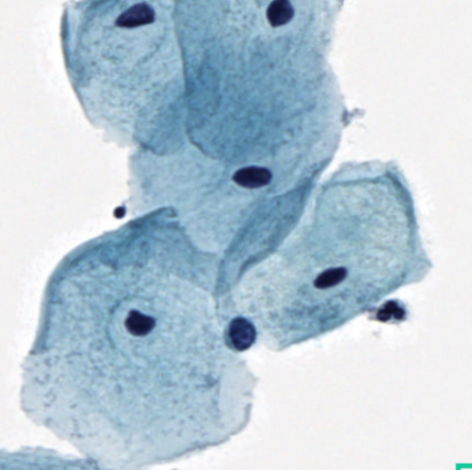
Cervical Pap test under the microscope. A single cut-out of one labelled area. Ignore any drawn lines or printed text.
Seen here: intermediate squamous cell(s) (category: normal cellular component).